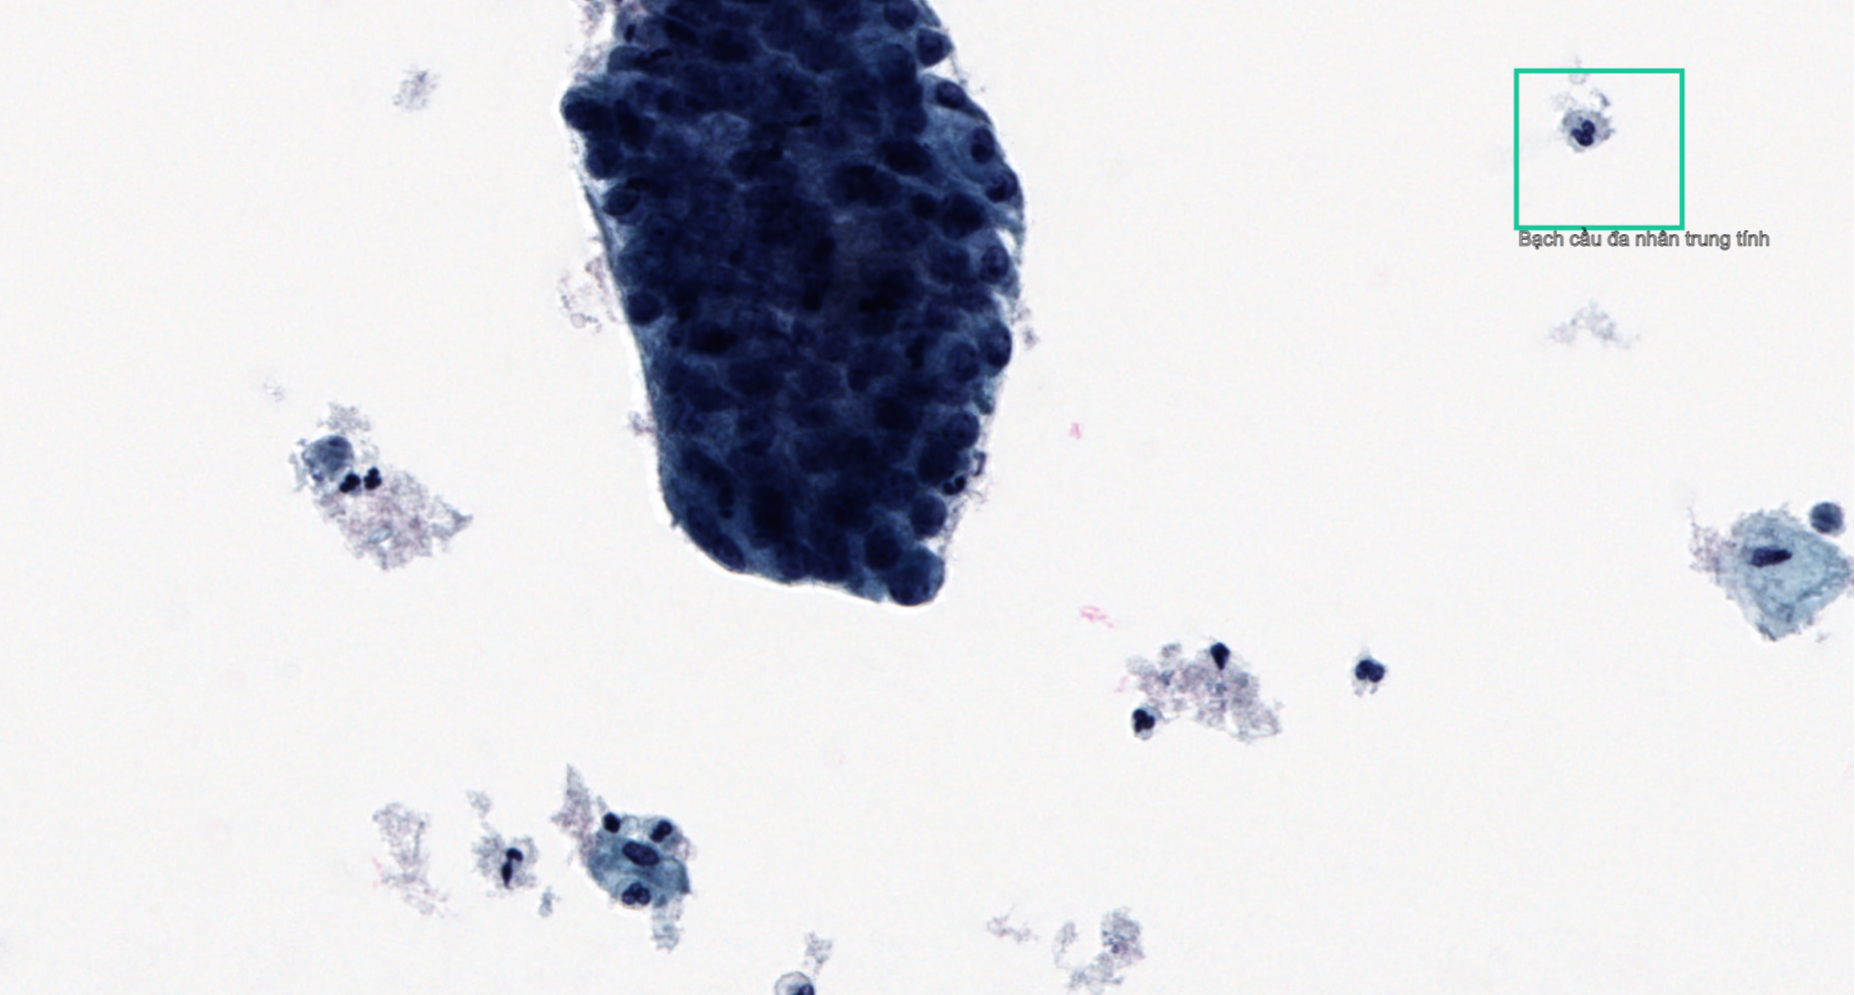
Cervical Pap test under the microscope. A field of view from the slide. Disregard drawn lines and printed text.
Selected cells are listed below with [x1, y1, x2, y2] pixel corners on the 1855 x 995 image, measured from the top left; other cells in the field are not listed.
1. Neutrophil(s): [305, 427, 449, 560]
2. Endocervical cell(s): [531, 9, 1137, 633]
3. Neutrophil(s): [1130, 705, 1169, 749]
4. Neutrophil(s): [1342, 636, 1412, 721]
5. Neutrophil(s): [1517, 71, 1683, 228]